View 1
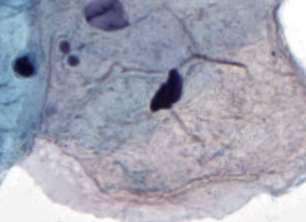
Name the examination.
Cervical cytology, Papanicolaou stain.
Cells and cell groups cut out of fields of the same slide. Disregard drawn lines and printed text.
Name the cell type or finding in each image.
Superficial squamous cell(s). Category: normal cellular component.
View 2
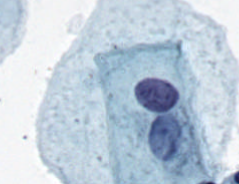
Read as intermediate squamous cell(s).
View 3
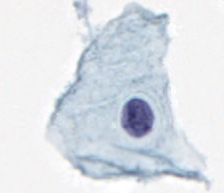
The finding here is intermediate squamous cell(s).
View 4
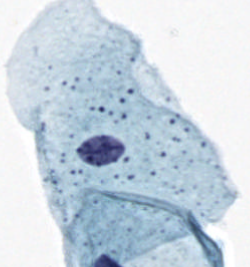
Seen here: intermediate squamous cell(s) (category: normal cellular component).
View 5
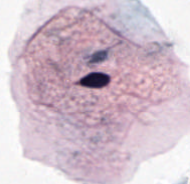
Seen here: superficial squamous cell(s) (category: normal cellular component).